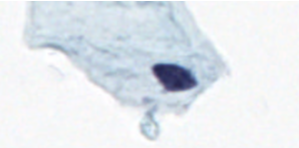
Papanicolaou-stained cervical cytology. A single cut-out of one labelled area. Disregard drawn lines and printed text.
Finding: intermediate squamous cell(s)
Category: normal cellular component